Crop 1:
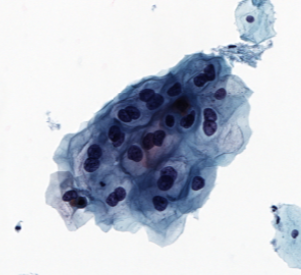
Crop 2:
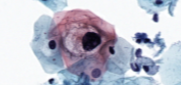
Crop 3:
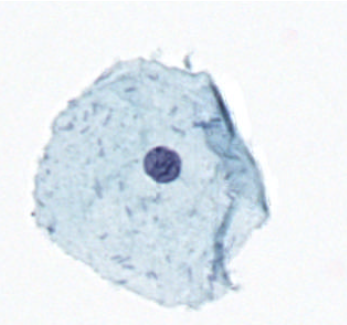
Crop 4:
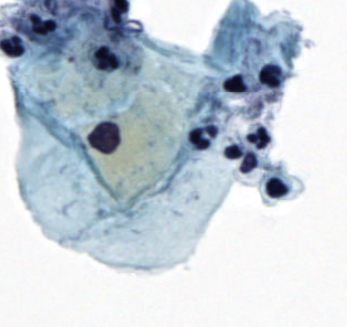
Papanicolaou-stained cervical cytology.
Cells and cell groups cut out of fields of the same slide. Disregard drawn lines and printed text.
Crop 1: low-grade squamous intraepithelial lesion (LSIL)
Crop 2: low-grade squamous intraepithelial lesion (LSIL)
Crop 3: intermediate squamous cell(s)
Crop 4: intermediate squamous cell(s)